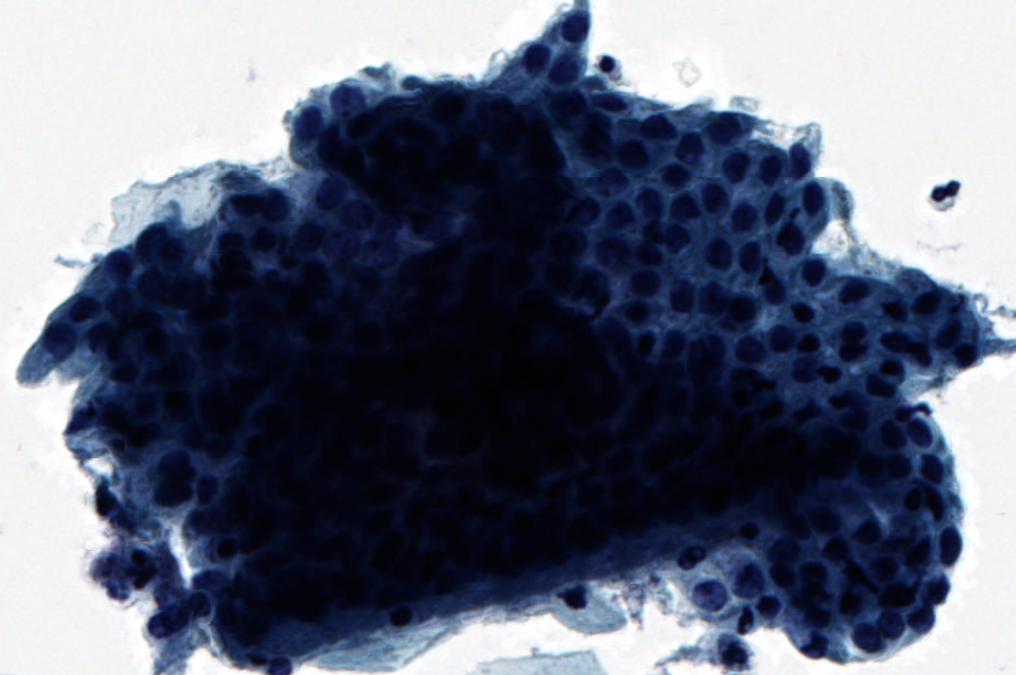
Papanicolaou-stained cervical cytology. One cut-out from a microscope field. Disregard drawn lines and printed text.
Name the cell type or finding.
This shows endocervical cell(s).